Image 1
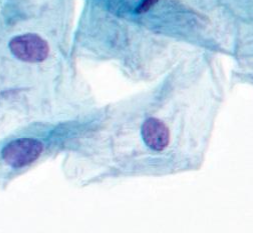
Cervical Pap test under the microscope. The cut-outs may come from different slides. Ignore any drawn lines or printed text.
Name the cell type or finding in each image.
The finding here is LSIL.
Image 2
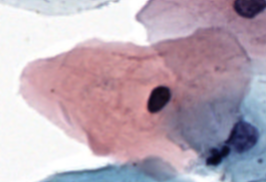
Superficial squamous cell(s). Category: normal cellular component.
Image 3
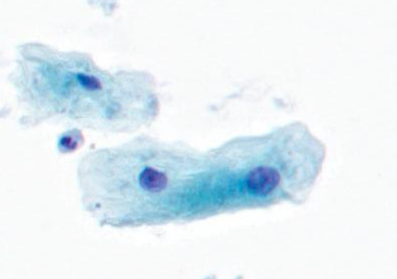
The finding here is intermediate squamous cell(s).
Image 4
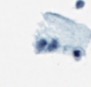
Read as Trichomonas vaginalis.
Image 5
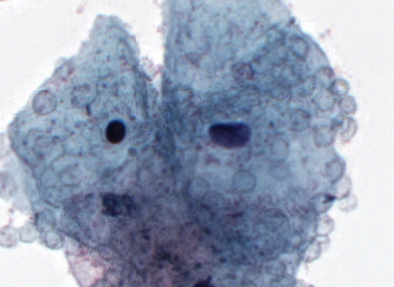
Intermediate squamous cell(s). Category: normal cellular component.